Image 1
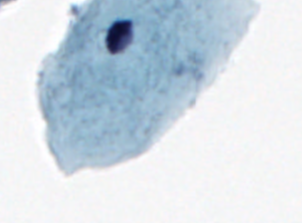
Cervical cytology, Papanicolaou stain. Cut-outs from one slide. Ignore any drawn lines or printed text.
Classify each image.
Read as intermediate squamous cell(s).
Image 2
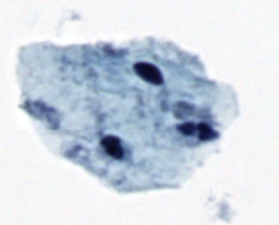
Read as superficial squamous cell(s).
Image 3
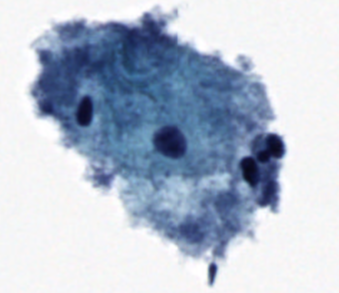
Read as Gardnerella vaginalis.
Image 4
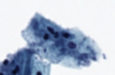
Gardnerella vaginalis.
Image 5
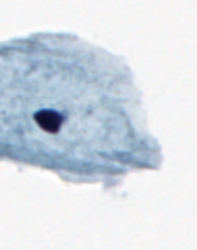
Read as superficial squamous cell(s).
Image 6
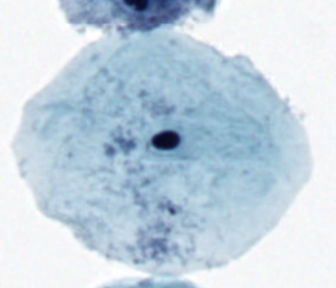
Superficial squamous cell(s). Category: normal cellular component.